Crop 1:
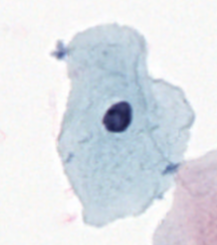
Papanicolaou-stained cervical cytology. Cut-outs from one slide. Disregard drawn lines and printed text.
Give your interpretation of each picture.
Intermediate squamous cell(s). Category: normal cellular component.
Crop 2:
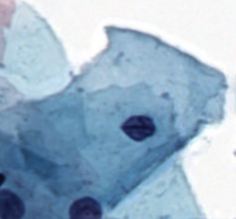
Interpretation: superficial squamous cell(s).